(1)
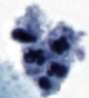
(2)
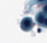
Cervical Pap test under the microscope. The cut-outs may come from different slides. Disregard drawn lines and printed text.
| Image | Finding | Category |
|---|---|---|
| 1 | neutrophil(s) | - |
| 2 | basal cell(s) | normal cellular component |